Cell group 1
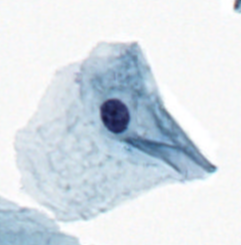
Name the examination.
Gynecologic cytology (Pap test).
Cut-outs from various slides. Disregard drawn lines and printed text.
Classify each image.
Intermediate squamous cell(s).
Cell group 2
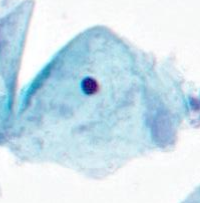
Read as superficial squamous cell(s).
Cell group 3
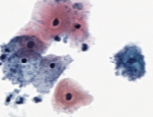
This shows shift in flora suggestive of bacterial vaginosis.
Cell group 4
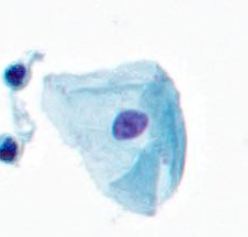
Intermediate squamous cell(s).